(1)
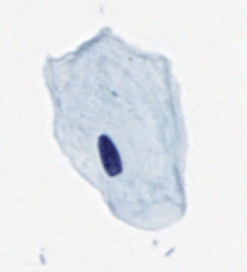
Pap test, light microscopy.
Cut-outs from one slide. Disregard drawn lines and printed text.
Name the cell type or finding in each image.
Interpretation: intermediate squamous cell(s).
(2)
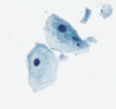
Seen here: superficial squamous cell(s) (category: normal cellular component).
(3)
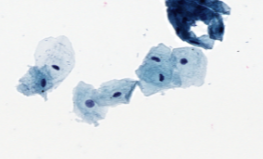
Read as superficial squamous cell(s).
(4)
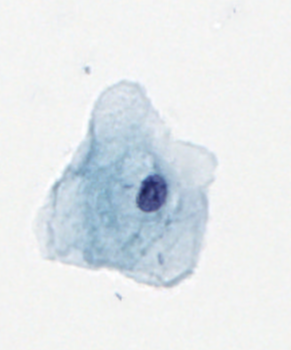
Interpretation: intermediate squamous cell(s).
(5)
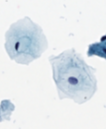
This shows intermediate squamous cell(s).